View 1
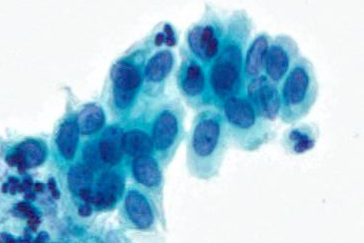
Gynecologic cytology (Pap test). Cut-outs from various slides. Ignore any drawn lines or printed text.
Squamous metaplasia.
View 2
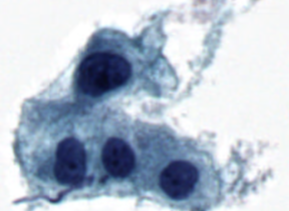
Read as atypical squamous cells of undetermined significance (ASC-US).
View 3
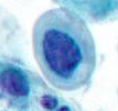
Read as atypical squamous cells, cannot exclude HSIL (ASC-H).
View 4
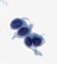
Atypical squamous cells, cannot exclude HSIL (ASC-H).